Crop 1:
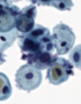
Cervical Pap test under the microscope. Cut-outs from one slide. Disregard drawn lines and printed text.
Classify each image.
High-grade squamous intraepithelial lesion (HSIL).
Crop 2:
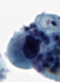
Seen here: high-grade squamous intraepithelial lesion (HSIL) (category: epithelial cell abnormality, squamous).
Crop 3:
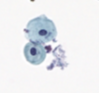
Parabasal cell(s). Category: normal cellular component.
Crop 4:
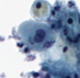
Seen here: LSIL (category: epithelial cell abnormality, squamous).
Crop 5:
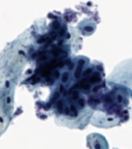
ASC-H.
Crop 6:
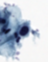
High-grade squamous intraepithelial lesion (HSIL). Category: epithelial cell abnormality, squamous.